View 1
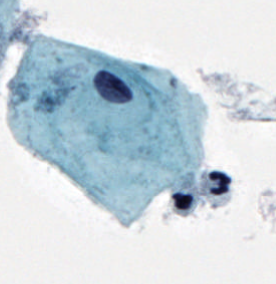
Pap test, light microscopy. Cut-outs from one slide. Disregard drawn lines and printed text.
The finding here is intermediate squamous cell(s).
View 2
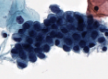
The finding here is endocervical glandular cell(s).
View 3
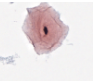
Superficial squamous cell(s).
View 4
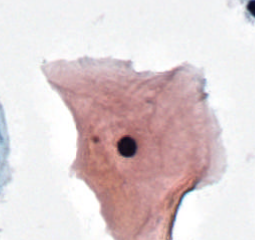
Interpretation: superficial squamous cell(s).